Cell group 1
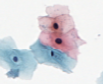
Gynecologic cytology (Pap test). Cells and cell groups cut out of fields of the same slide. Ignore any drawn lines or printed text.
Finding: superficial squamous cell(s)
Category: normal cellular component
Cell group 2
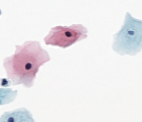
Finding: superficial squamous cell(s)
Category: normal cellular component
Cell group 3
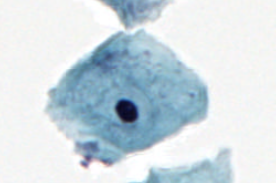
Finding: superficial squamous cell(s)
Category: normal cellular component
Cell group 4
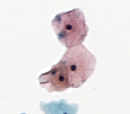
Finding: superficial squamous cell(s)
Category: normal cellular component
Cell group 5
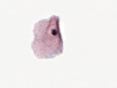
Finding: superficial squamous cell(s)
Category: normal cellular component
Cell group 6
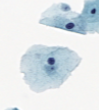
Finding: superficial squamous cell(s)
Category: normal cellular component